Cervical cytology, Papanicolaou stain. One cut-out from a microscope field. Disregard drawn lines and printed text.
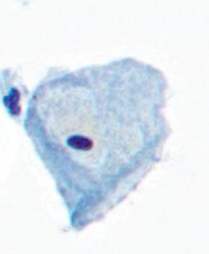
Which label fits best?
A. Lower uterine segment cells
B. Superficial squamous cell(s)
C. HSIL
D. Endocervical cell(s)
B. Superficial squamous cell(s)